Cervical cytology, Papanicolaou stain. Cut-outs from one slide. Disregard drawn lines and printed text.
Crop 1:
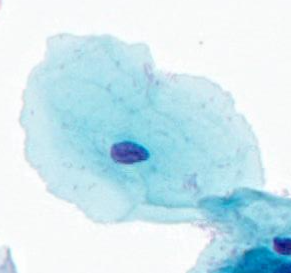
Read as intermediate squamous cell(s).
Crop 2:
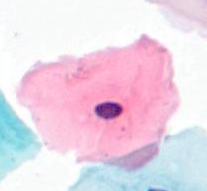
Seen here: superficial squamous cell(s) (category: normal cellular component).
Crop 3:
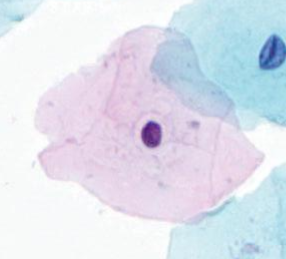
Seen here: superficial squamous cell(s) (category: normal cellular component).
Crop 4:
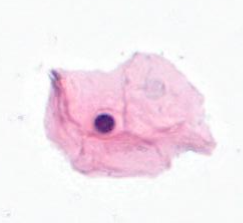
Read as superficial squamous cell(s).
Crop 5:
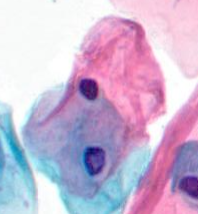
This shows superficial squamous cell(s).
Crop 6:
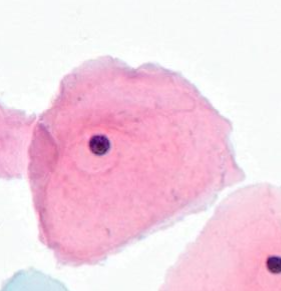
Superficial squamous cell(s).
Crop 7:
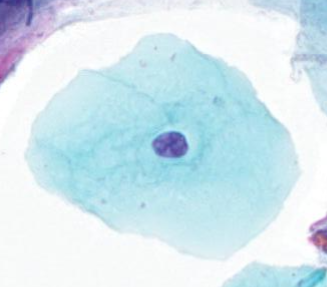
The finding here is intermediate squamous cell(s).
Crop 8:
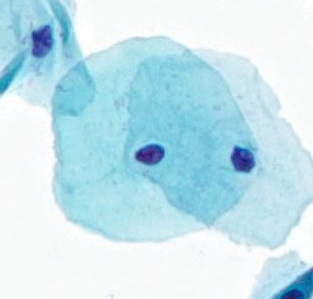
The finding here is superficial squamous cell(s).